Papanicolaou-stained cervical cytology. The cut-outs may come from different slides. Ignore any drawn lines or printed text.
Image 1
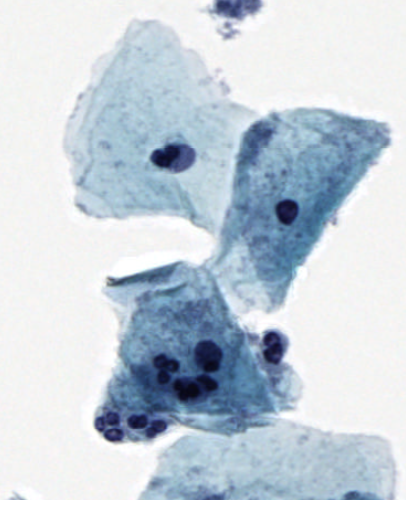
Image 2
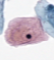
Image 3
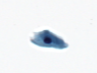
Image 1: superficial squamous cell(s)
Image 2: intermediate squamous cell(s)
Image 3: squamous metaplasia